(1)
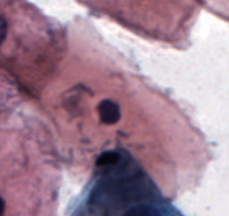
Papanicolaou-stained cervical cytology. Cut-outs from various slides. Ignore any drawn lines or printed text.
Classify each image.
Interpretation: superficial squamous cell(s).
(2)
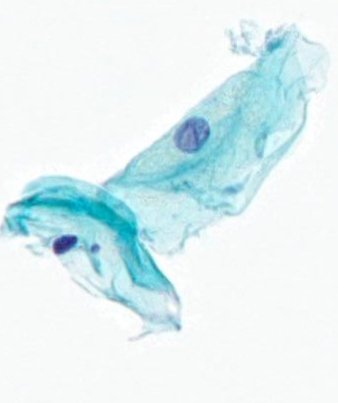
Interpretation: intermediate squamous cell(s).
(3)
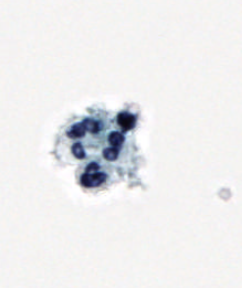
Read as neutrophil(s).
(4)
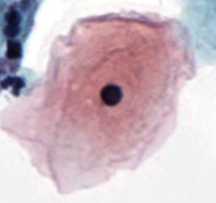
Seen here: superficial squamous cell(s) (category: normal cellular component).
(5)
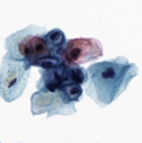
The finding here is low-grade squamous intraepithelial lesion (LSIL).